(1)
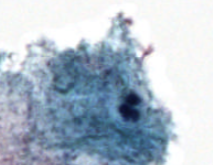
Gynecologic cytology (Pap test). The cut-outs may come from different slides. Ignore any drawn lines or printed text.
{"finding": "Gardnerella vaginalis", "category": "organism"}
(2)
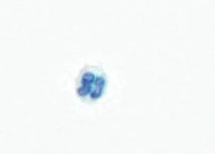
{"finding": "neutrophil(s)"}
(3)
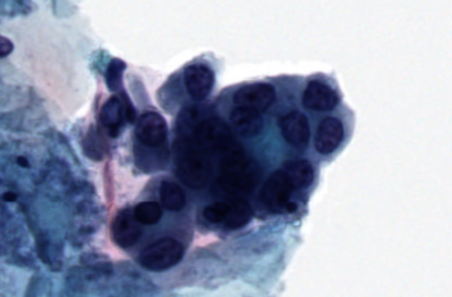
{"finding": "squamous metaplasia", "category": "non-neoplastic finding"}
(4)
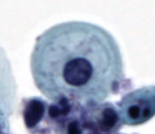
{"finding": "parabasal cell(s)", "category": "normal cellular component"}